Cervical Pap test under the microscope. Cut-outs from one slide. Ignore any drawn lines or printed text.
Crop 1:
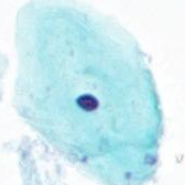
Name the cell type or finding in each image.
Interpretation: superficial squamous cell(s).
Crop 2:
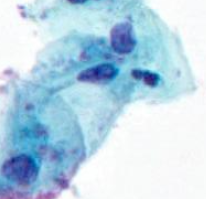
Read as superficial squamous cell(s).
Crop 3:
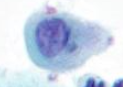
Read as squamous metaplasia.
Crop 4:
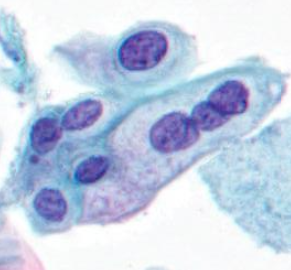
This shows LSIL.
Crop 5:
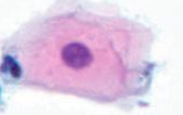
Interpretation: superficial squamous cell(s).